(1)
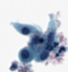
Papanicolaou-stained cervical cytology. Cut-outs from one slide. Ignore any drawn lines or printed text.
Read as squamous metaplasia.
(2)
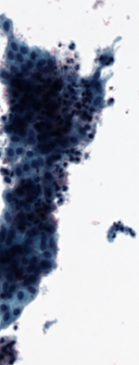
Seen here: parabasal cell(s) (category: normal cellular component).